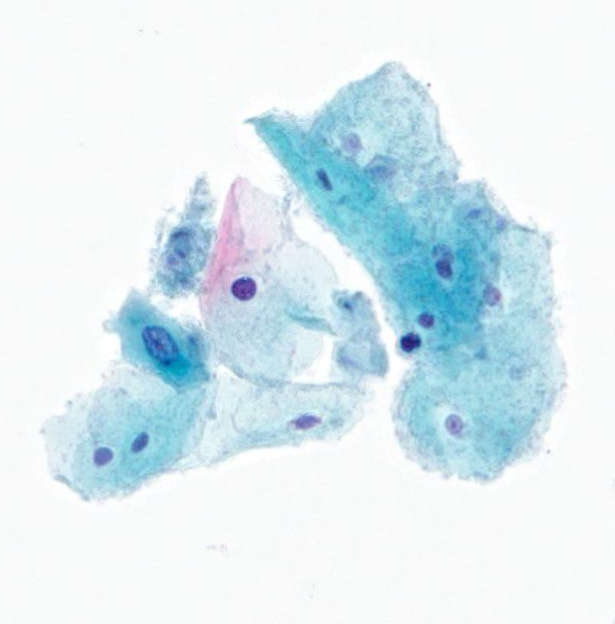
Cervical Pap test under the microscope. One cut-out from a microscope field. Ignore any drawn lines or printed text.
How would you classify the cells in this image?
The finding here is superficial squamous cell(s).